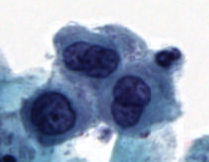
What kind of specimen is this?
Pap test, light microscopy.
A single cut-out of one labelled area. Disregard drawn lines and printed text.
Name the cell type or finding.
Seen here: high-grade squamous intraepithelial lesion (HSIL) (category: epithelial cell abnormality, squamous).